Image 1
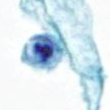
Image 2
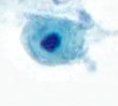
Gynecologic cytology (Pap test).
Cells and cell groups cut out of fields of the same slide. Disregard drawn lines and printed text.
Image 1: polymorphonuclear neutrophil(s)
Image 2: squamous metaplasia